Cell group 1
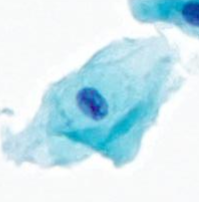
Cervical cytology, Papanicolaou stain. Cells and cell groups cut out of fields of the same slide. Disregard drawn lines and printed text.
Intermediate squamous cell(s).
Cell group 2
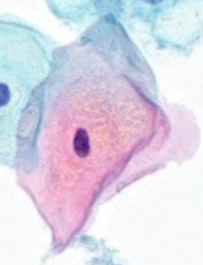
The finding here is superficial squamous cell(s).
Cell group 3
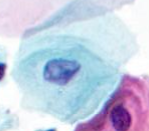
The finding here is atypical squamous cells of undetermined significance (ASC-US).
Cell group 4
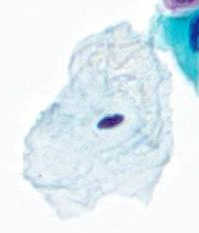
Interpretation: superficial squamous cell(s).
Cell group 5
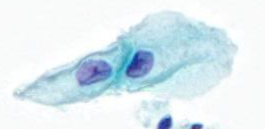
This shows atypical squamous cells of undetermined significance (ASC-US).
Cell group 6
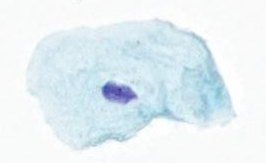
The finding here is intermediate squamous cell(s).